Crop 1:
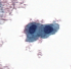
Cervical Pap test under the microscope.
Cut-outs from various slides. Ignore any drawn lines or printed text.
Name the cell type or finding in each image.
Interpretation: squamous metaplasia.
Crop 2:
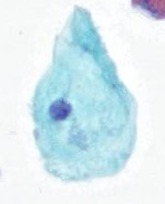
Read as intermediate squamous cell(s).